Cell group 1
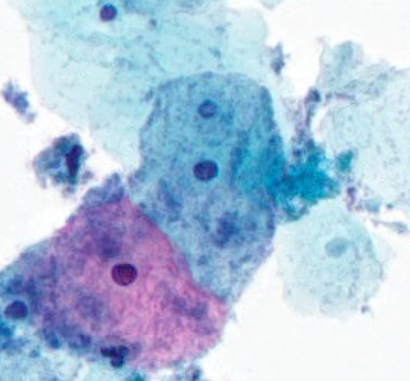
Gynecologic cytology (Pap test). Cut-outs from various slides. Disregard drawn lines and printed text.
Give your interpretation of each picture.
Gardnerella vaginalis (shift in flora suggestive of bacterial vaginosis). Category: organism.
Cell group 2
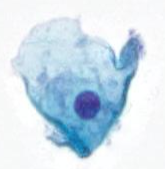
The finding here is intermediate squamous cell(s).
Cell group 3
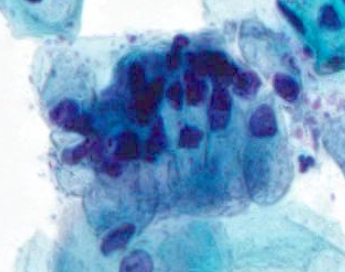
Interpretation: endocervical glandular cell(s).
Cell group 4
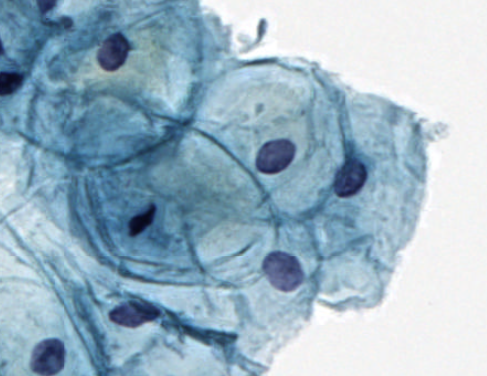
Intermediate squamous cell(s).